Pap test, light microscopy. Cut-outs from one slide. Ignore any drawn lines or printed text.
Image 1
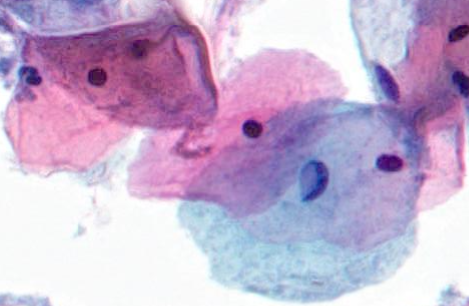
Read as superficial squamous cell(s).
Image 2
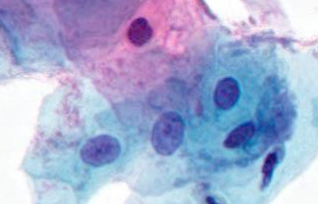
The finding here is LSIL.
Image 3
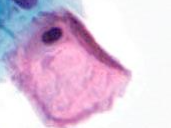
Superficial squamous cell(s). Category: normal cellular component.
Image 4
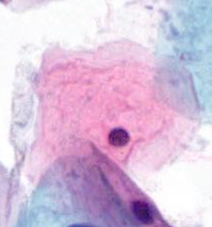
Read as superficial squamous cell(s).